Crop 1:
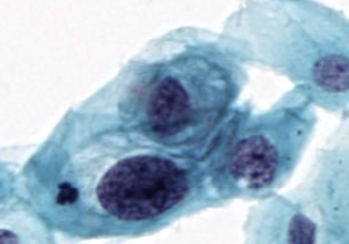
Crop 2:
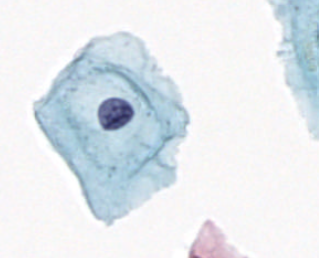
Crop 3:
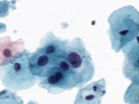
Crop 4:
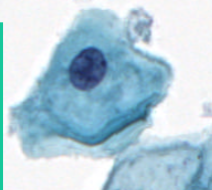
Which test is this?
Pap test, light microscopy.
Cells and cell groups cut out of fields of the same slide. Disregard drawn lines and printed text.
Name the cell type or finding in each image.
Crop 1: LSIL
Crop 2: intermediate squamous cell(s)
Crop 3: LSIL
Crop 4: intermediate squamous cell(s)